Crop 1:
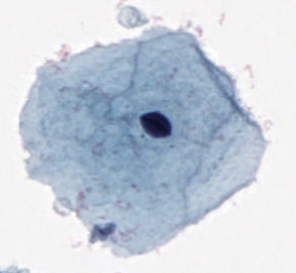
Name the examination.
Gynecologic cytology (Pap test).
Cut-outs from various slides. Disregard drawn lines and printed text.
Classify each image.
Seen here: intermediate squamous cell(s) (category: normal cellular component).
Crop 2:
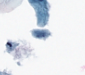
Seen here: Trichomonas vaginalis (category: organism).
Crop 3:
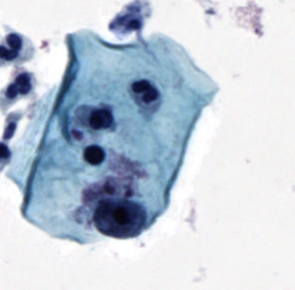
Seen here: intermediate squamous cell(s) (category: normal cellular component).
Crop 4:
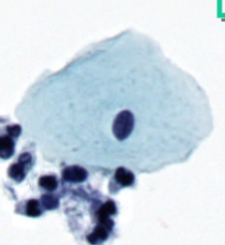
Intermediate squamous cell(s). Category: normal cellular component.